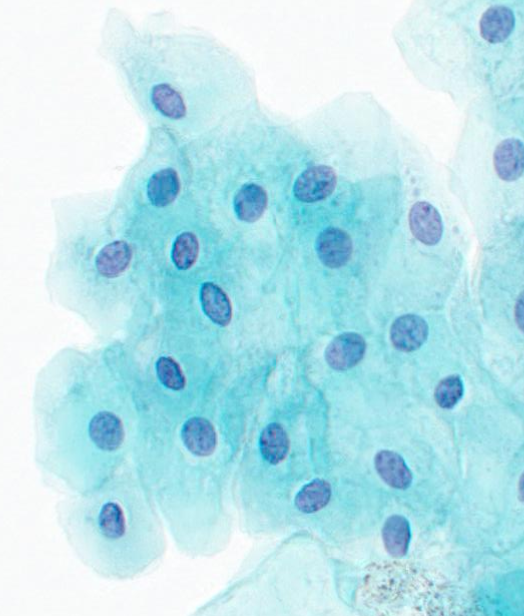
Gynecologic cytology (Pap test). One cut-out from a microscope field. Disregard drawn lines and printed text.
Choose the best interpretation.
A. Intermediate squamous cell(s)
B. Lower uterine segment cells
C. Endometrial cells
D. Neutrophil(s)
A. Intermediate squamous cell(s)